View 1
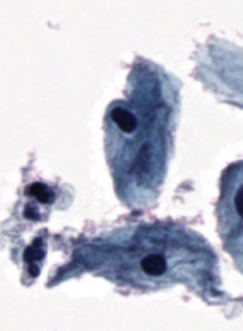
Cervical cytology, Papanicolaou stain.
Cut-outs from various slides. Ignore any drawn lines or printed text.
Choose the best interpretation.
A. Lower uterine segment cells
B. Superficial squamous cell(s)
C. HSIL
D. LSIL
B. Superficial squamous cell(s)
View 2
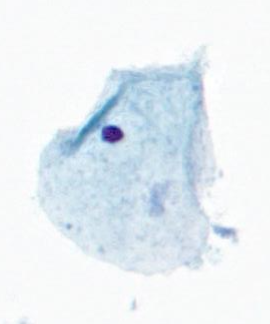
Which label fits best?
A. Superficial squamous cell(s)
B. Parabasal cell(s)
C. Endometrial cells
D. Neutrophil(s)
A. Superficial squamous cell(s)